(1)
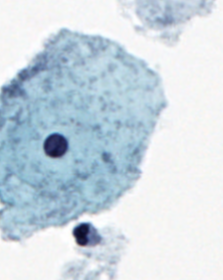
Pap test, light microscopy.
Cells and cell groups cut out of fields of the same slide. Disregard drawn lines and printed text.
Interpretation: intermediate squamous cell(s).
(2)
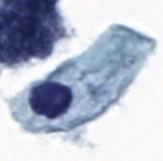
Low-grade squamous intraepithelial lesion (LSIL). Category: epithelial cell abnormality, squamous.
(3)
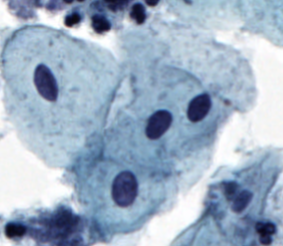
Intermediate squamous cell(s).
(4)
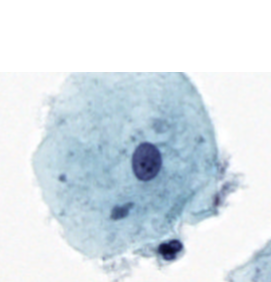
Interpretation: intermediate squamous cell(s).
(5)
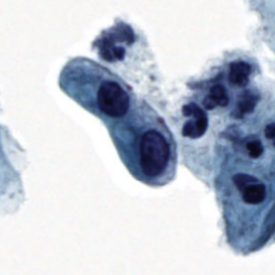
Read as ASC-H.
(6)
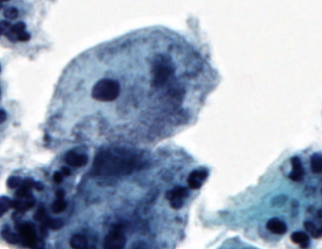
Gardnerella vaginalis (shift in flora suggestive of bacterial vaginosis).
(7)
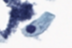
Low-grade squamous intraepithelial lesion (LSIL).
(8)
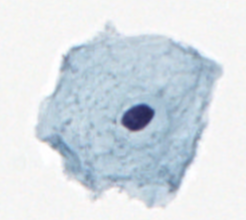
Intermediate squamous cell(s). Category: normal cellular component.